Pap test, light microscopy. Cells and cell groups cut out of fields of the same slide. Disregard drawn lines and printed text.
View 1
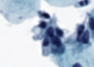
Finding: endocervical cell(s)
Category: normal cellular component
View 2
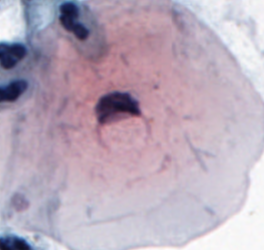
Finding: superficial squamous cell(s)
Category: normal cellular component
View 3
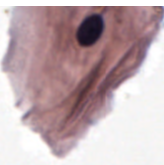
Finding: superficial squamous cell(s)
Category: normal cellular component